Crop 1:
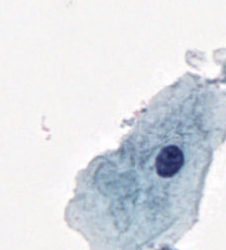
Papanicolaou-stained cervical cytology.
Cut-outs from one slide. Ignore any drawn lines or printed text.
{"finding": "intermediate squamous cell(s)", "category": "normal cellular component"}
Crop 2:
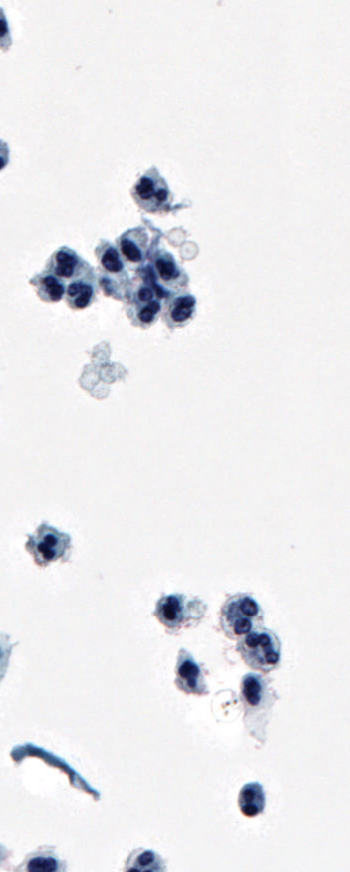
{"finding": "neutrophil(s)"}
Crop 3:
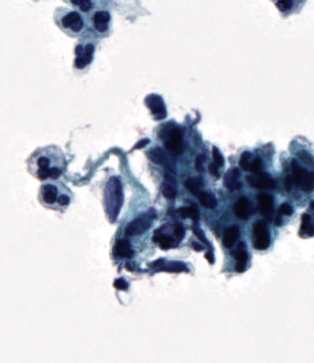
{"finding": "neutrophil(s)"}
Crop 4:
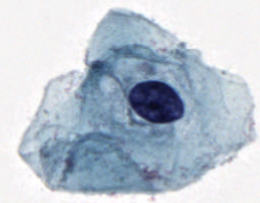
{"finding": "squamous cell(s) with repair", "category": "non-neoplastic finding"}
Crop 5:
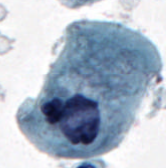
{"finding": "LSIL", "category": "epithelial cell abnormality, squamous"}
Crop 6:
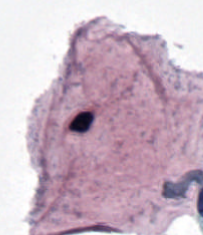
{"finding": "superficial squamous cell(s)", "category": "normal cellular component"}
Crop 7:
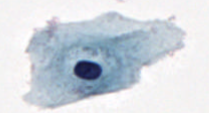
{"finding": "squamous cell(s) with repair", "category": "non-neoplastic finding"}
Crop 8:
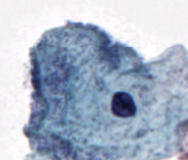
{"finding": "intermediate squamous cell(s)", "category": "normal cellular component"}